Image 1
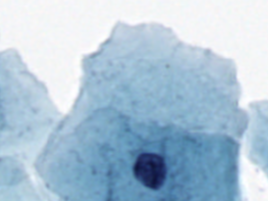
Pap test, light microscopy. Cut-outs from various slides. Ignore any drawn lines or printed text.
Interpretation: intermediate squamous cell(s).
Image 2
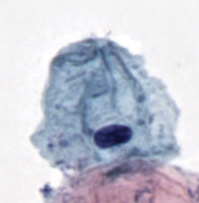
Seen here: intermediate squamous cell(s) (category: normal cellular component).
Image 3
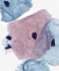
Seen here: superficial squamous cell(s) (category: normal cellular component).